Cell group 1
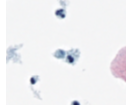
Pap test, light microscopy.
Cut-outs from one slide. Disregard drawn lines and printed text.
Seen here: Trichomonas vaginalis (category: organism).
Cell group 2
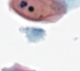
The finding here is Trichomonas vaginalis.
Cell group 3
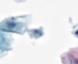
This shows Trichomonas vaginalis.
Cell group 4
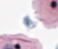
Trichomonas vaginalis.
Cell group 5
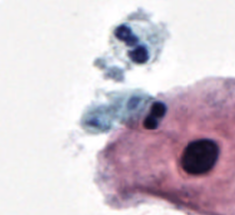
Interpretation: Trichomonas vaginalis.
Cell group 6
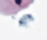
Trichomonas vaginalis. Category: organism.
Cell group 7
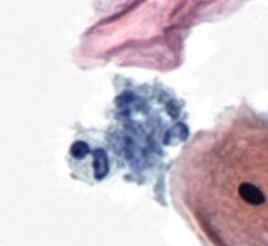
This shows superficial squamous cell(s).
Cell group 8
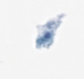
Seen here: Trichomonas vaginalis (category: organism).